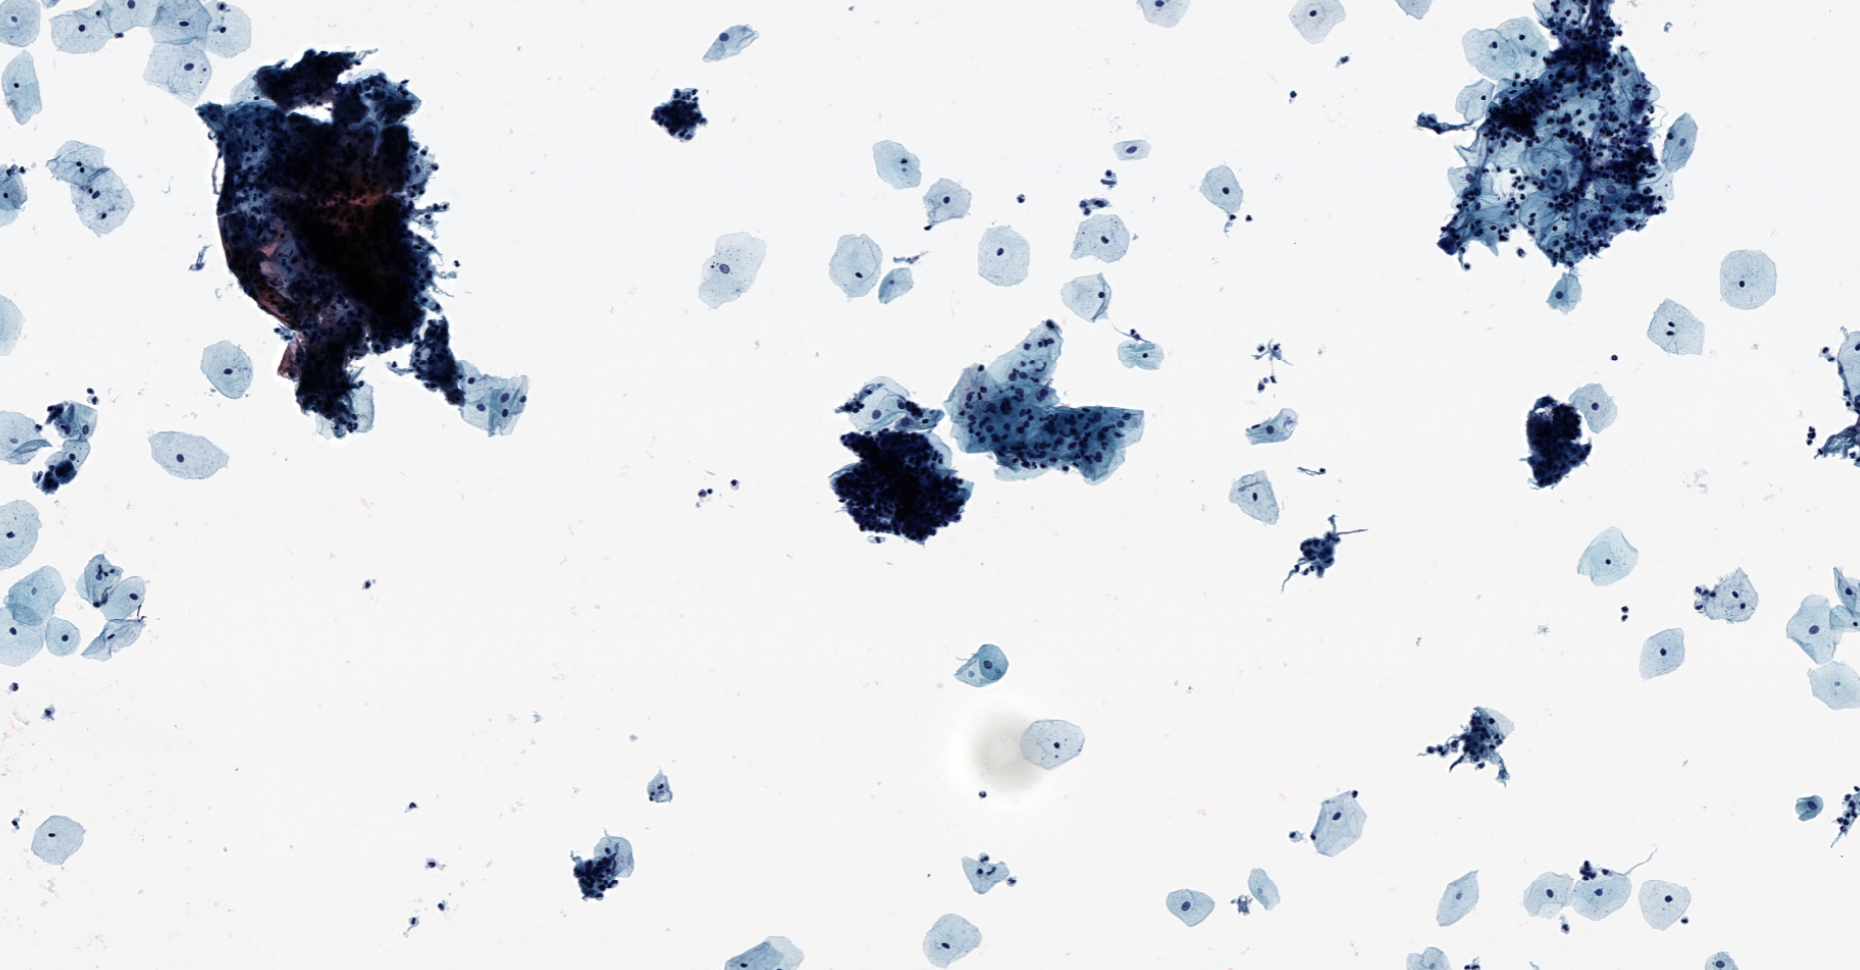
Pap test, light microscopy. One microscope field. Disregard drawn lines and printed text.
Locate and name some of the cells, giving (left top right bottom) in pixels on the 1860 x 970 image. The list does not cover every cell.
- (412 853 474 940): polymorphonuclear neutrophil(s)
- (690 459 742 522): polymorphonuclear neutrophil(s)
- (1281 54 1365 114): polymorphonuclear neutrophil(s)